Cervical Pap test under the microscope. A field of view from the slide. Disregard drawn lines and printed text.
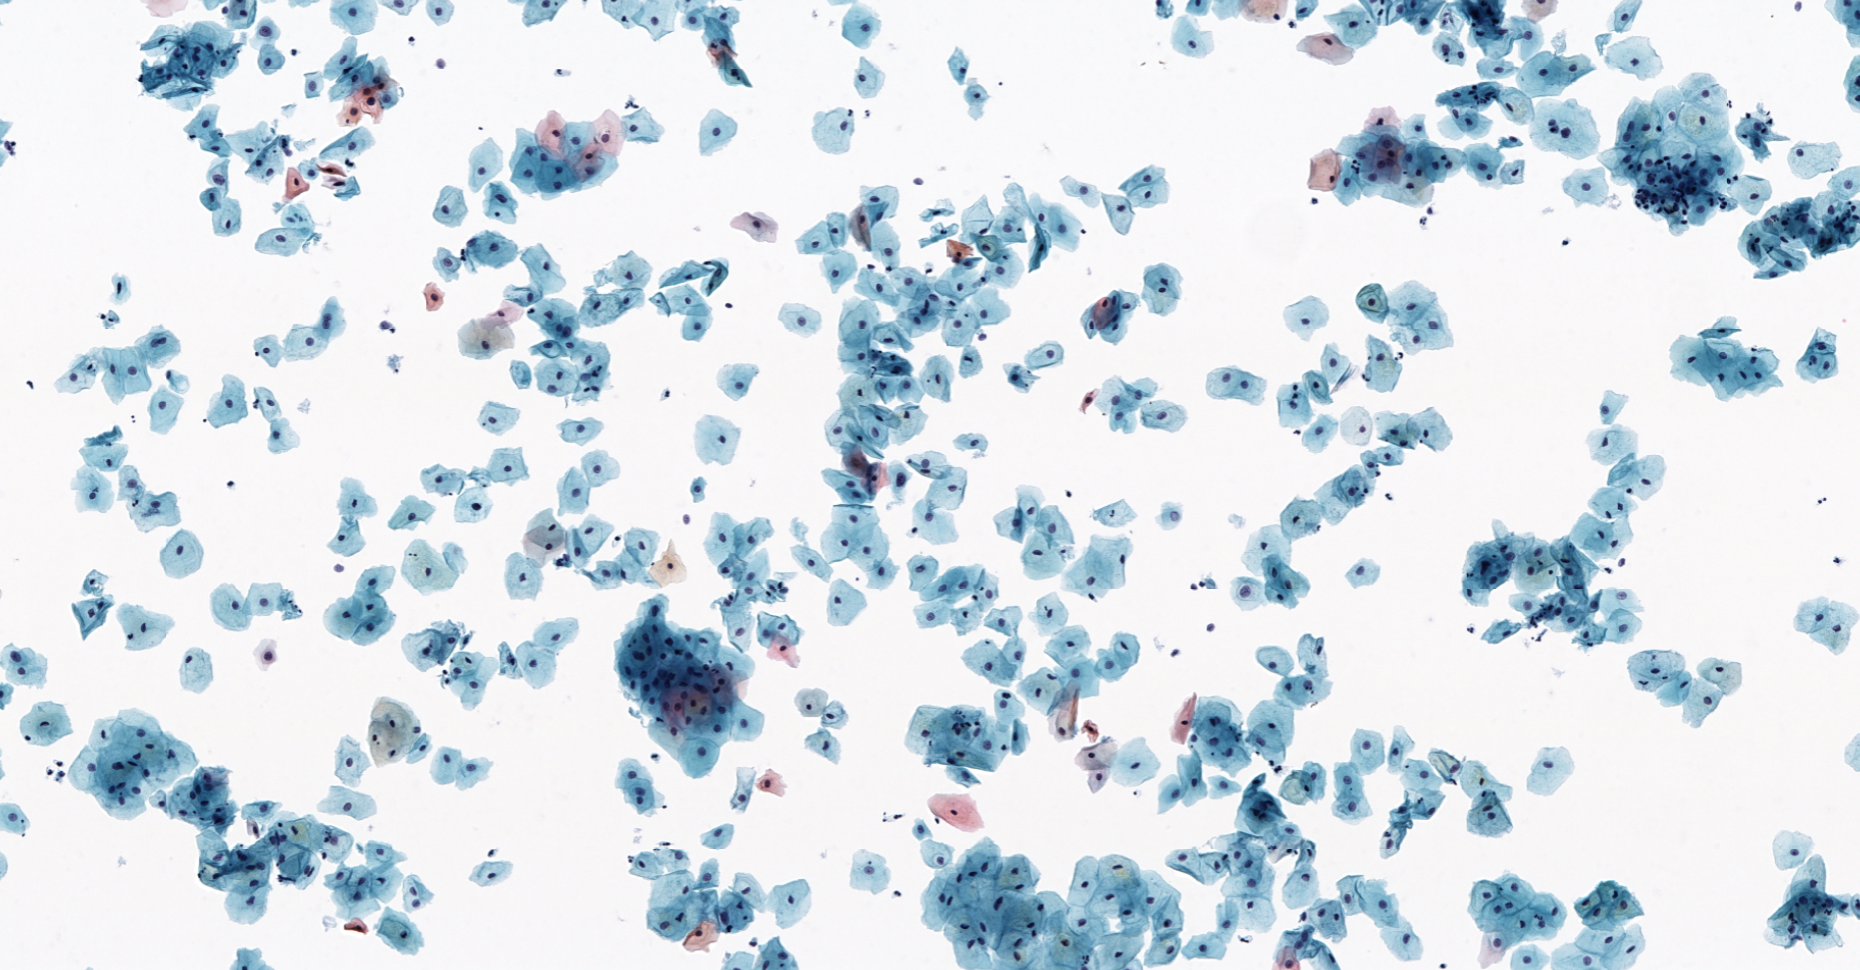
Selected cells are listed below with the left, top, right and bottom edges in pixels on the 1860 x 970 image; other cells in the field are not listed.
Atypical squamous cells of undetermined significance (ASC-US) at left=870, top=448, right=936, bottom=515